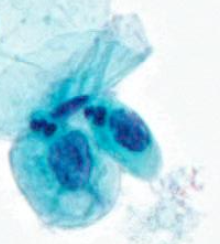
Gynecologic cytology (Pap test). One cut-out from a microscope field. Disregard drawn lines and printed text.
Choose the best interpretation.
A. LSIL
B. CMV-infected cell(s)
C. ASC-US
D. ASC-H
C. ASC-US